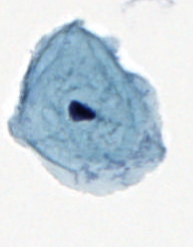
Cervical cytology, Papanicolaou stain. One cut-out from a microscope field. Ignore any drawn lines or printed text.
{"finding": "superficial squamous cell(s)", "category": "normal cellular component"}